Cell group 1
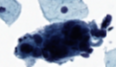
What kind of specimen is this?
Gynecologic cytology (Pap test).
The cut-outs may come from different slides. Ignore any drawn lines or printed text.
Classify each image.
Atypical squamous cells, cannot exclude HSIL (ASC-H).
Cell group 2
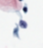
The finding here is Trichomonas vaginalis.
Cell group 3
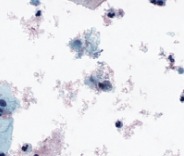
Interpretation: Trichomonas vaginalis.
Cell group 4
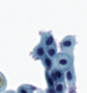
Seen here: atypical squamous cells, cannot exclude HSIL (ASC-H) (category: epithelial cell abnormality, squamous).
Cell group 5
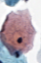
The finding here is superficial squamous cell(s).
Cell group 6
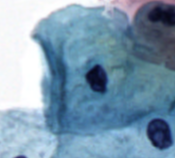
Intermediate squamous cell(s). Category: normal cellular component.
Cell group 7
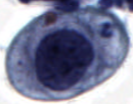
Interpretation: atypical squamous cells, cannot exclude HSIL (ASC-H).
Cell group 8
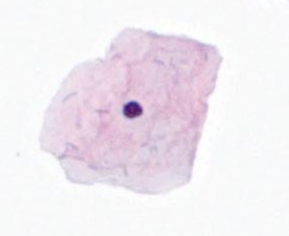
Superficial squamous cell(s).